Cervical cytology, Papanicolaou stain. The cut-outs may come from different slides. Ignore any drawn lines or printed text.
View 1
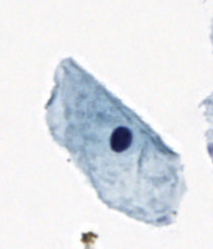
Interpretation: intermediate squamous cell(s).
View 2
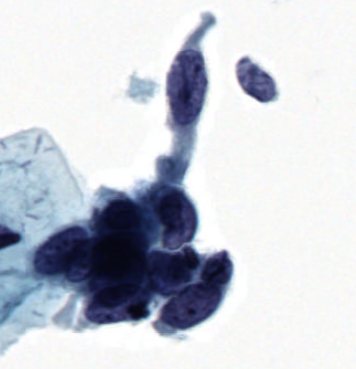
Adenocarcinoma, NOS. Category: epithelial cell abnormality, glandular.
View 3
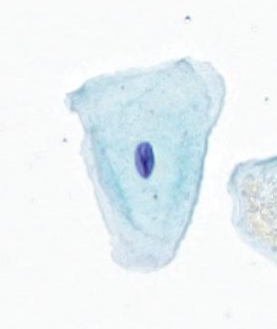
The finding here is intermediate squamous cell(s).
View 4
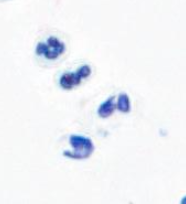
The finding here is neutrophil(s).